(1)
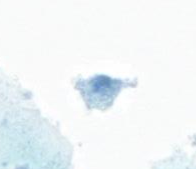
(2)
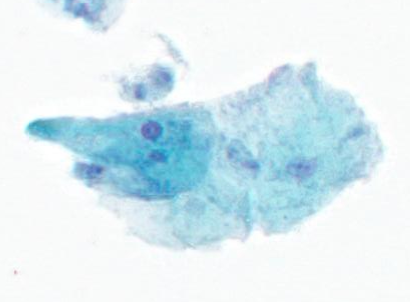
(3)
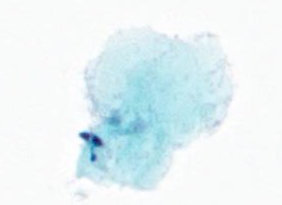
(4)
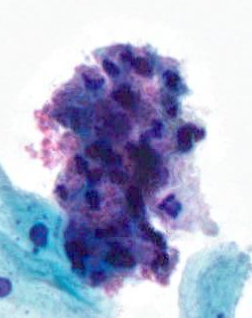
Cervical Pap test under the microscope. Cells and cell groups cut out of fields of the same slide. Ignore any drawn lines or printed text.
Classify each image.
Image 1: Trichomonas vaginalis
Image 2: Trichomonas vaginalis
Image 3: superficial squamous cell(s)
Image 4: polymorphonuclear neutrophil(s)